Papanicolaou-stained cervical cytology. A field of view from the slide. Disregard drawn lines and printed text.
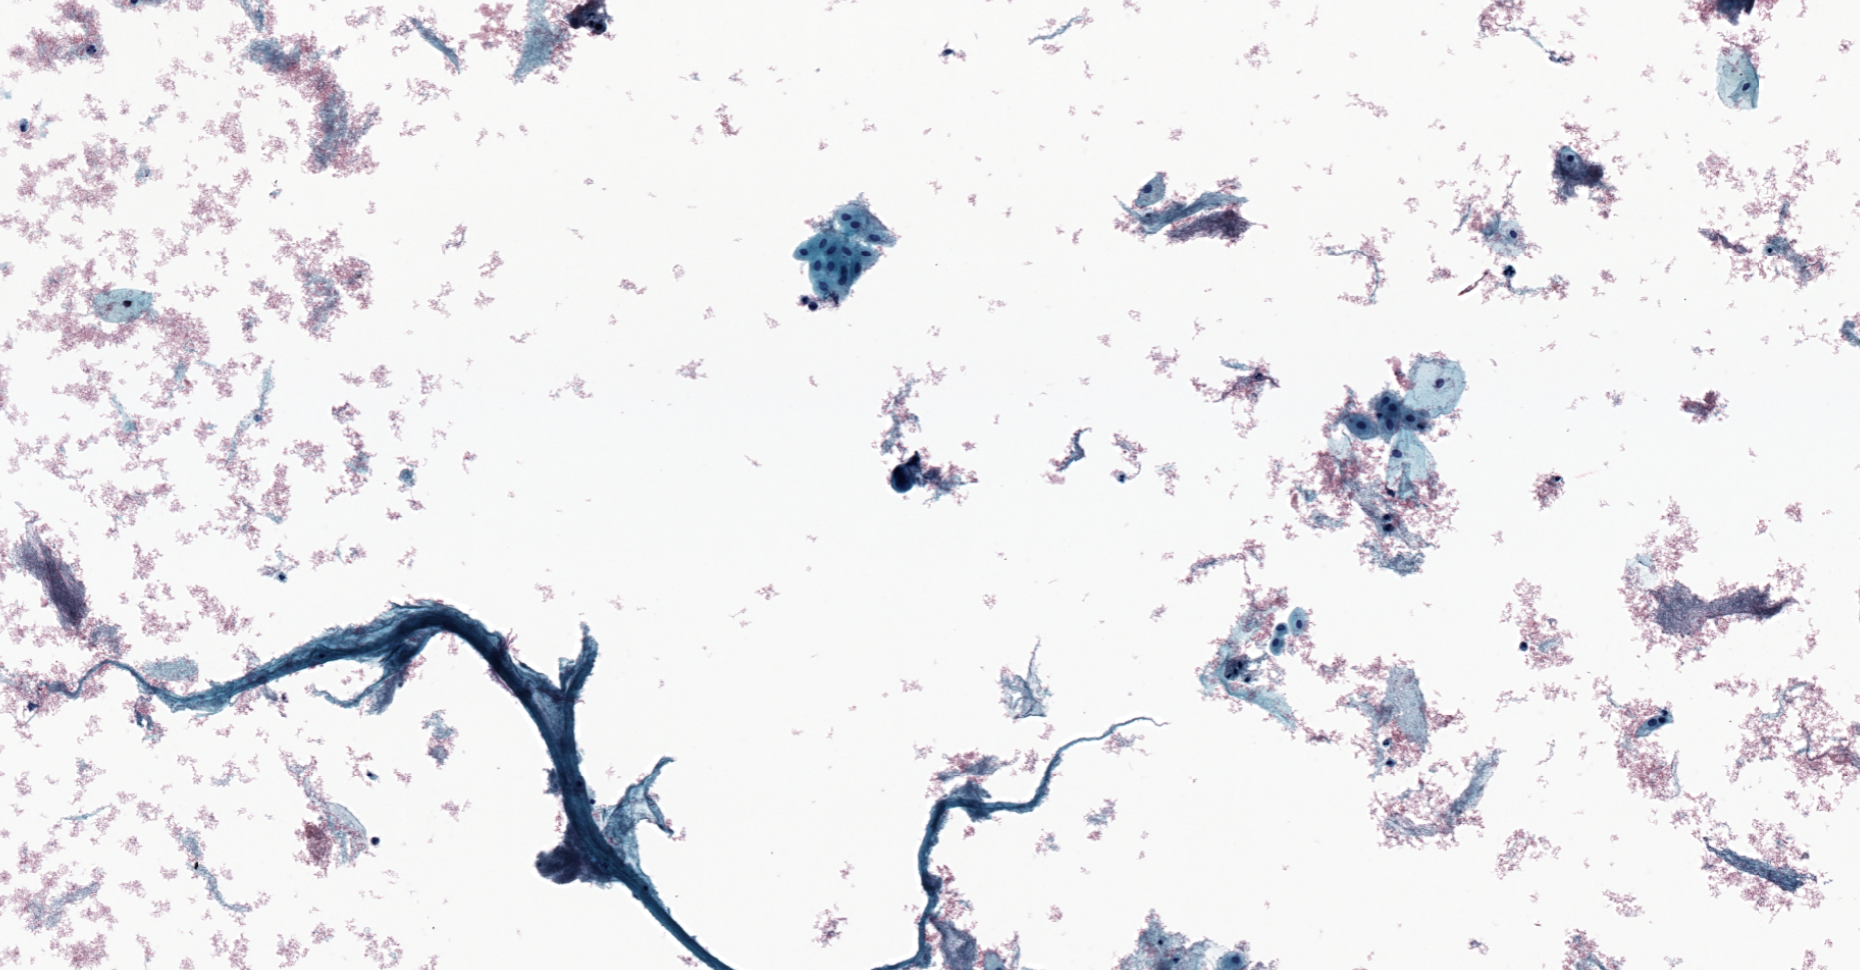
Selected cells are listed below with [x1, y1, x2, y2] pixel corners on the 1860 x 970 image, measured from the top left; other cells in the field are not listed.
1. Squamous metaplasia: [736, 179, 920, 333]
2. Squamous metaplasia: [1289, 369, 1463, 475]